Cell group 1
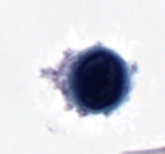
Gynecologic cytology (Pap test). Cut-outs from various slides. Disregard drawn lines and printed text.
Atypical squamous cells, cannot exclude HSIL (ASC-H). Category: epithelial cell abnormality, squamous.
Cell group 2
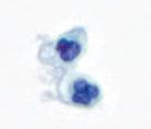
Neutrophil(s).
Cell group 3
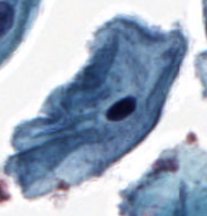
Interpretation: superficial squamous cell(s).